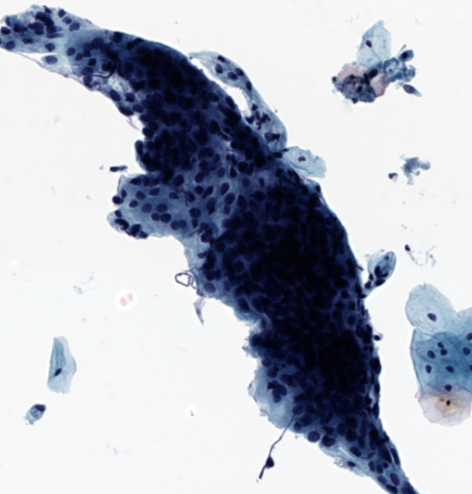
Papanicolaou-stained cervical cytology.
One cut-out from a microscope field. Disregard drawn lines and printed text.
{"finding": "ASC-H", "category": "epithelial cell abnormality, squamous"}